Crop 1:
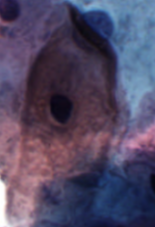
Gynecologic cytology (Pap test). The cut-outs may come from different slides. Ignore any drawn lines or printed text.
Finding: superficial squamous cell(s)
Category: normal cellular component
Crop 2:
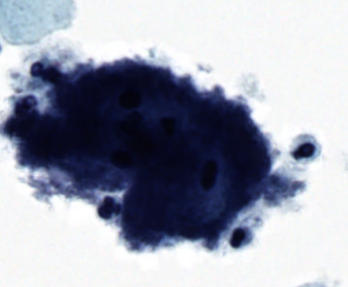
Finding: shift in flora suggestive of bacterial vaginosis
Category: organism
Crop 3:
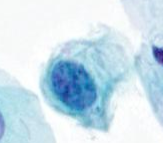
Finding: ASC-US
Category: epithelial cell abnormality, squamous
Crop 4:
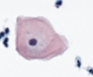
Finding: superficial squamous cell(s)
Category: normal cellular component
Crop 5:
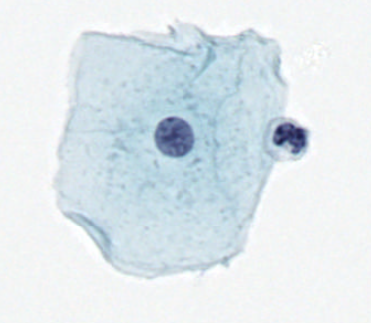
Finding: intermediate squamous cell(s)
Category: normal cellular component
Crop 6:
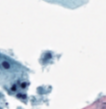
Finding: Trichomonas vaginalis
Category: organism